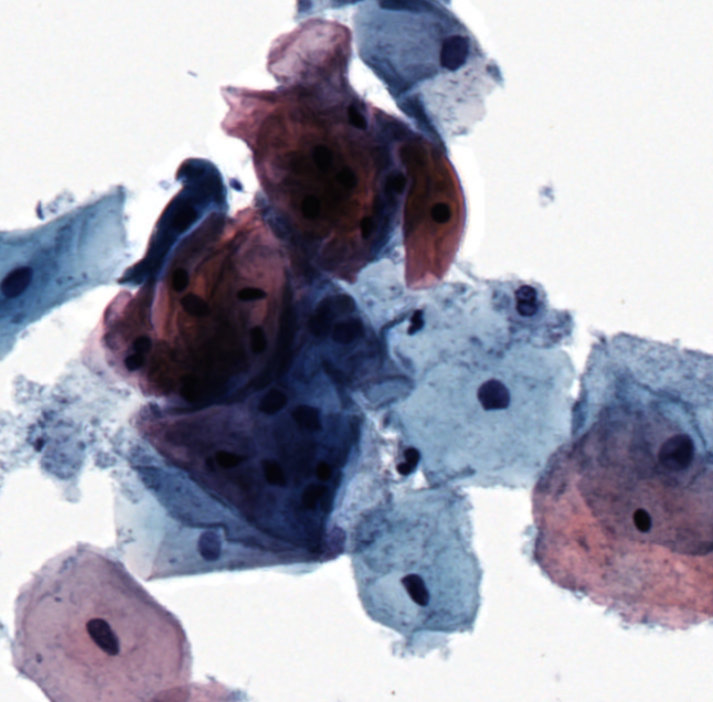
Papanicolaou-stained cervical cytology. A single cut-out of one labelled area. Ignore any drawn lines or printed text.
Read as shift in flora suggestive of bacterial vaginosis.